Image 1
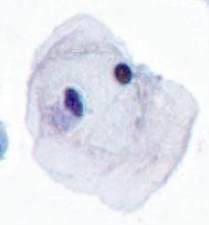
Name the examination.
Pap test, light microscopy.
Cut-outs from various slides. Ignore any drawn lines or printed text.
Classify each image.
Read as superficial squamous cell(s).
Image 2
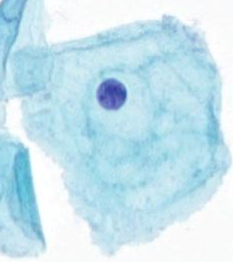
Intermediate squamous cell(s).
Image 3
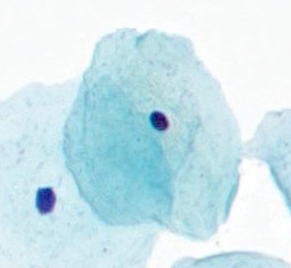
Superficial squamous cell(s). Category: normal cellular component.
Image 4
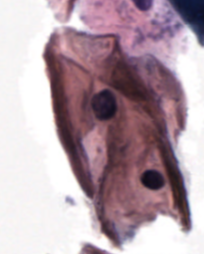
The finding here is superficial squamous cell(s).
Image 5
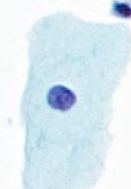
Interpretation: intermediate squamous cell(s).
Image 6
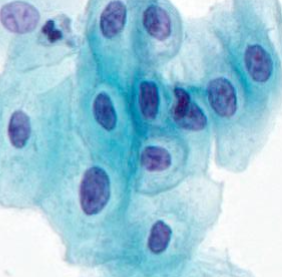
Interpretation: intermediate squamous cell(s).